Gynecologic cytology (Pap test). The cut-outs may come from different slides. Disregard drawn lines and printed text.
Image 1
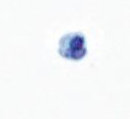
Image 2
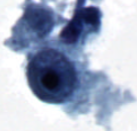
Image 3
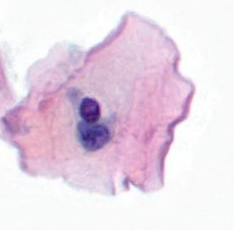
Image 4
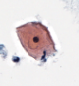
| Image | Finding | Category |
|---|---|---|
| 1 | polymorphonuclear neutrophil(s) | - |
| 2 | basal cell(s) | normal cellular component |
| 3 | superficial squamous cell(s) | normal cellular component |
| 4 | superficial squamous cell(s) | normal cellular component |